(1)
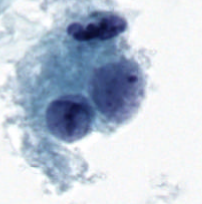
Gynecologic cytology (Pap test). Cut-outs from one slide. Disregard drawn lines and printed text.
Finding: low-grade squamous intraepithelial lesion (LSIL)
Category: epithelial cell abnormality, squamous
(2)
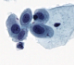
Finding: parabasal cell(s)
Category: normal cellular component
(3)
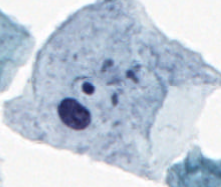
Finding: intermediate squamous cell(s)
Category: normal cellular component
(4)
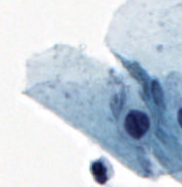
Finding: intermediate squamous cell(s)
Category: normal cellular component